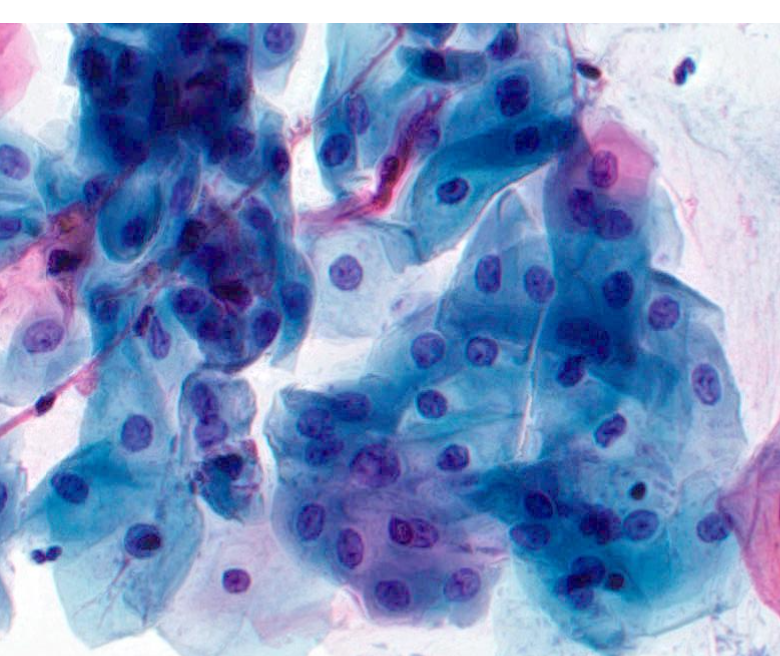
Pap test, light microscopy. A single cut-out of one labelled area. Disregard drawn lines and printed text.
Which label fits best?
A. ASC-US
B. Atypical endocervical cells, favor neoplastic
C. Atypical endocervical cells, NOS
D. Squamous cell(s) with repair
A. ASC-US